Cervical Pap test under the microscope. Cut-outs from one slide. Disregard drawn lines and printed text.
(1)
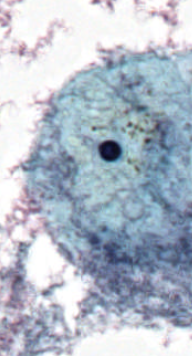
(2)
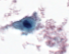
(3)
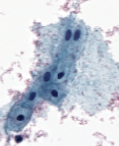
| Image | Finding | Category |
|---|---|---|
| 1 | superficial squamous cell(s) | normal cellular component |
| 2 | squamous metaplasia | non-neoplastic finding |
| 3 | squamous metaplasia | non-neoplastic finding |